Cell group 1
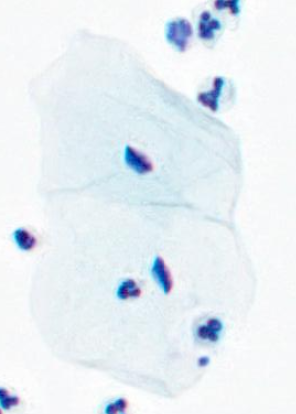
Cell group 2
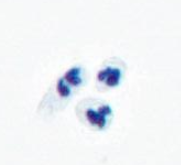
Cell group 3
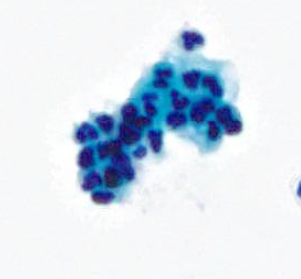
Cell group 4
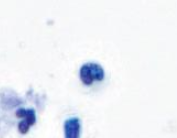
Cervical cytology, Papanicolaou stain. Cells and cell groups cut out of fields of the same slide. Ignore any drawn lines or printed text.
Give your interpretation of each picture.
Cell group 1: superficial squamous cell(s)
Cell group 2: polymorphonuclear neutrophil(s)
Cell group 3: polymorphonuclear neutrophil(s)
Cell group 4: polymorphonuclear neutrophil(s)